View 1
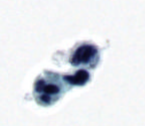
Papanicolaou-stained cervical cytology.
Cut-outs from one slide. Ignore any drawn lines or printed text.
Interpretation: neutrophil(s).
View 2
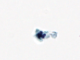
Interpretation: neutrophil(s).
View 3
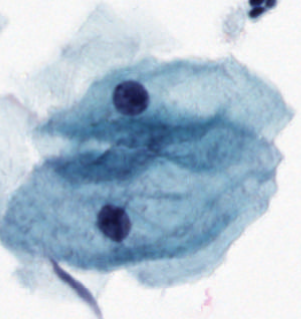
Read as intermediate squamous cell(s).
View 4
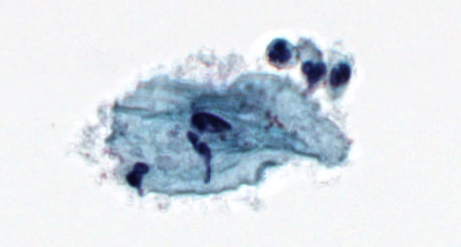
Intermediate squamous cell(s). Category: normal cellular component.
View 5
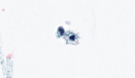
Neutrophil(s).